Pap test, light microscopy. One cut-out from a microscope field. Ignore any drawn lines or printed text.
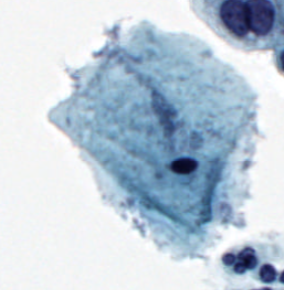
The finding here is superficial squamous cell(s).